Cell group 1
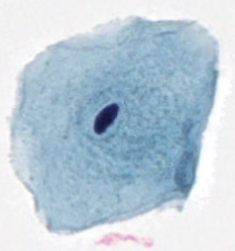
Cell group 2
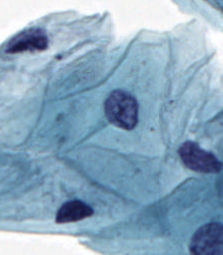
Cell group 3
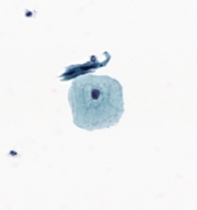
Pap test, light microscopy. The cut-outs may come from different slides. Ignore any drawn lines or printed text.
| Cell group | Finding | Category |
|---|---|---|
| 1 | intermediate squamous cell(s) | normal cellular component |
| 2 | intermediate squamous cell(s) | normal cellular component |
| 3 | intermediate squamous cell(s) | normal cellular component |